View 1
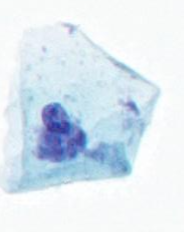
Cervical cytology, Papanicolaou stain.
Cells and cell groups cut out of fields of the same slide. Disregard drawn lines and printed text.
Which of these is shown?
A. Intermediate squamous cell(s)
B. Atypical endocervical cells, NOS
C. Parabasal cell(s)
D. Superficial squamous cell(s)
A. Intermediate squamous cell(s)
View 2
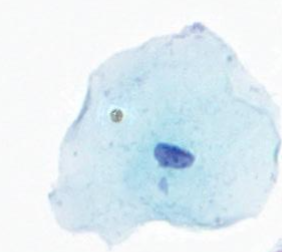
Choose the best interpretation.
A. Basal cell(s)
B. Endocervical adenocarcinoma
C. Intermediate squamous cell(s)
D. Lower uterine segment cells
C. Intermediate squamous cell(s)
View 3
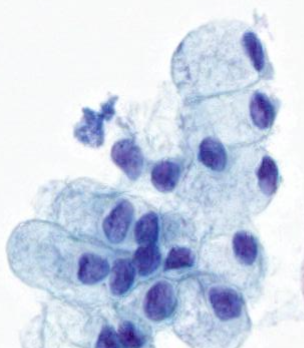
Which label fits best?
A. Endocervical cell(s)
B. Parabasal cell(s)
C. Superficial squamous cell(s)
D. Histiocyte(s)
A. Endocervical cell(s)